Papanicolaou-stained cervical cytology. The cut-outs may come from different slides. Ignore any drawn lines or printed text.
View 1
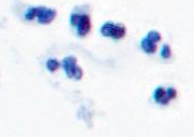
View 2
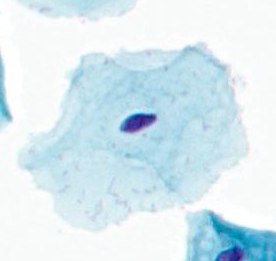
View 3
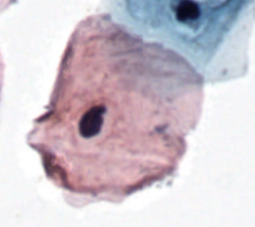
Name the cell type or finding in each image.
View 1: neutrophil(s)
View 2: superficial squamous cell(s)
View 3: superficial squamous cell(s)